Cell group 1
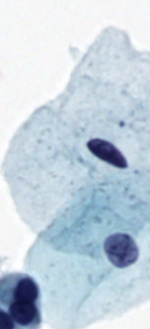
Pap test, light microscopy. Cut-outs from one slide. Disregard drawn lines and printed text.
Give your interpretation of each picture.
This shows intermediate squamous cell(s).
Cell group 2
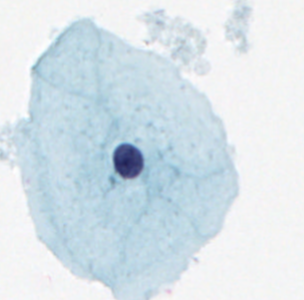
Read as intermediate squamous cell(s).
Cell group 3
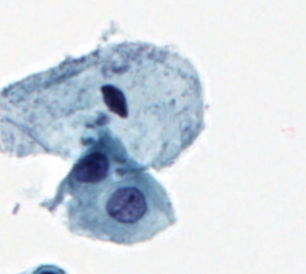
Read as intermediate squamous cell(s).
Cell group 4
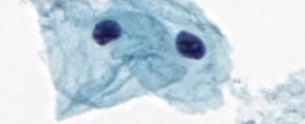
Intermediate squamous cell(s).